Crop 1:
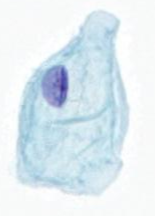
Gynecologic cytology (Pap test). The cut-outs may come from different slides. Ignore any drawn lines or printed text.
This shows intermediate squamous cell(s).
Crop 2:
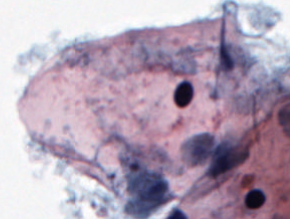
Seen here: superficial squamous cell(s) (category: normal cellular component).
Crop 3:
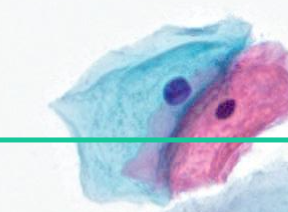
Superficial squamous cell(s).